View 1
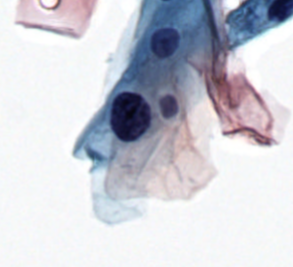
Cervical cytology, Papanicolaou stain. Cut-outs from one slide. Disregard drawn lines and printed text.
{"finding": "LSIL", "category": "epithelial cell abnormality, squamous"}
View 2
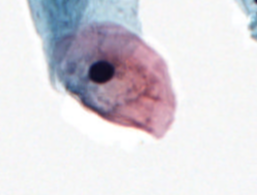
{"finding": "superficial squamous cell(s)", "category": "normal cellular component"}
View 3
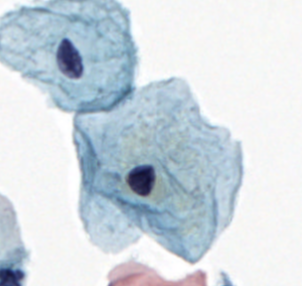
{"finding": "intermediate squamous cell(s)", "category": "normal cellular component"}
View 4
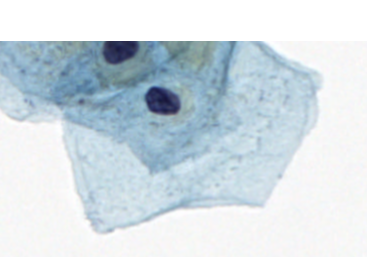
{"finding": "intermediate squamous cell(s)", "category": "normal cellular component"}
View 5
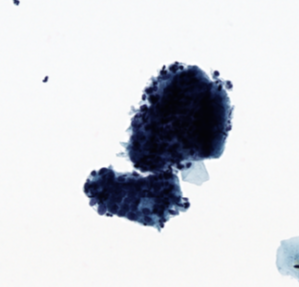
{"finding": "endocervical cell(s)", "category": "normal cellular component"}